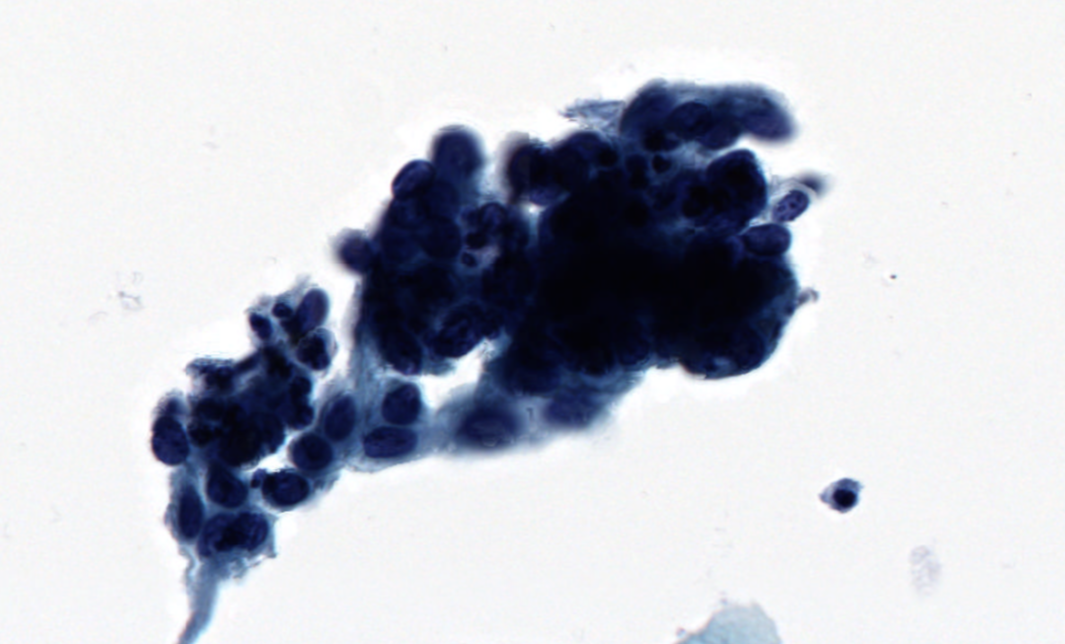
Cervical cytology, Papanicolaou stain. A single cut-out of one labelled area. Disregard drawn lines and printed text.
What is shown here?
Seen here: ASC-H (category: epithelial cell abnormality, squamous).